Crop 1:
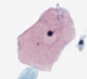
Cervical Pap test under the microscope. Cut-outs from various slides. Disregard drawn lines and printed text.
{"finding": "superficial squamous cell(s)", "category": "normal cellular component"}
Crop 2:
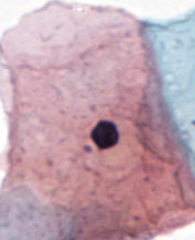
{"finding": "superficial squamous cell(s)", "category": "normal cellular component"}
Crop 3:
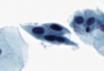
{"finding": "ASC-H", "category": "epithelial cell abnormality, squamous"}
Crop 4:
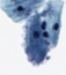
{"finding": "Gardnerella vaginalis", "category": "organism"}
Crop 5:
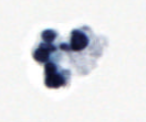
{"finding": "neutrophil(s)"}
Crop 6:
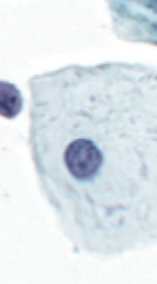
{"finding": "intermediate squamous cell(s)", "category": "normal cellular component"}
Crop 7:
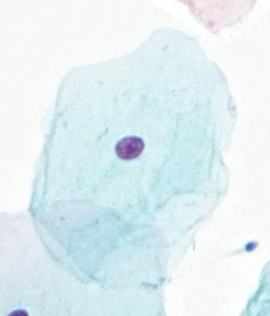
{"finding": "superficial squamous cell(s)", "category": "normal cellular component"}
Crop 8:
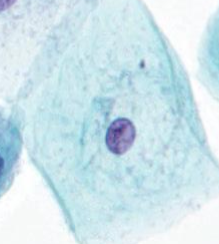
{"finding": "intermediate squamous cell(s)", "category": "normal cellular component"}